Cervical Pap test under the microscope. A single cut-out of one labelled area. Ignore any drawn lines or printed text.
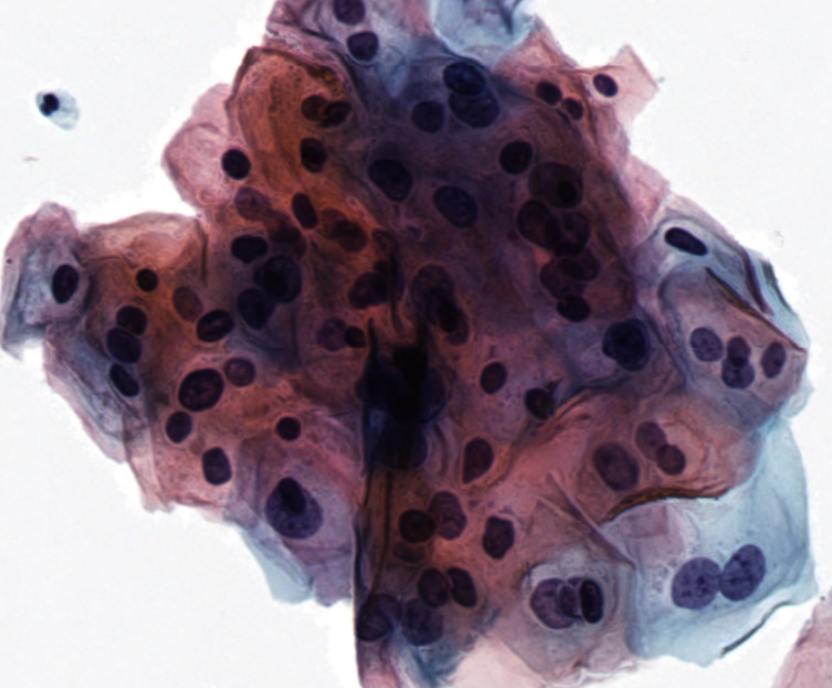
Seen here: low-grade squamous intraepithelial lesion (LSIL) (category: epithelial cell abnormality, squamous).